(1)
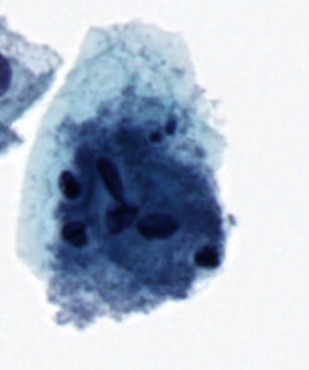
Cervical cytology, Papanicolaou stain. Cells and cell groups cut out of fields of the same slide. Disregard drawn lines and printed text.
{"finding": "Gardnerella vaginalis", "category": "organism"}
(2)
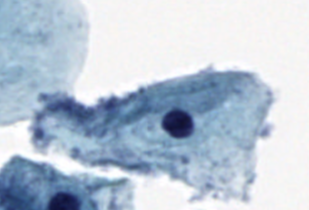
{"finding": "intermediate squamous cell(s)", "category": "normal cellular component"}
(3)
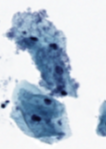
{"finding": "Gardnerella vaginalis", "category": "organism"}
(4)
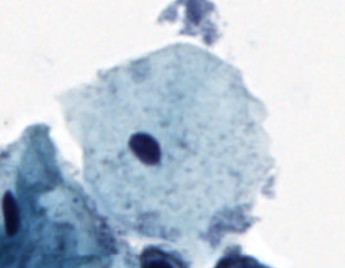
{"finding": "intermediate squamous cell(s)", "category": "normal cellular component"}
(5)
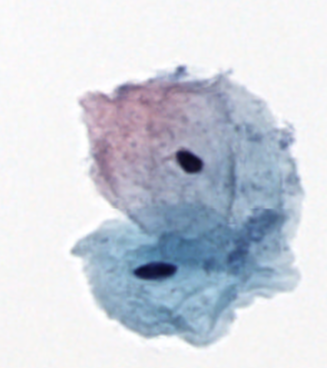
{"finding": "superficial squamous cell(s)", "category": "normal cellular component"}
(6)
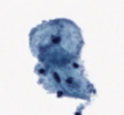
{"finding": "Gardnerella vaginalis", "category": "organism"}
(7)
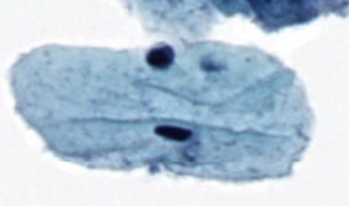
{"finding": "superficial squamous cell(s)", "category": "normal cellular component"}
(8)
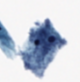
{"finding": "Gardnerella vaginalis", "category": "organism"}